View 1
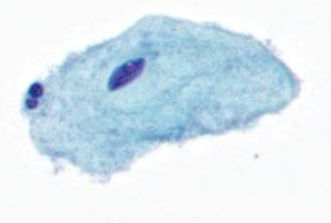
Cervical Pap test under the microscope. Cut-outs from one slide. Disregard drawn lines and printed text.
ASC-US.
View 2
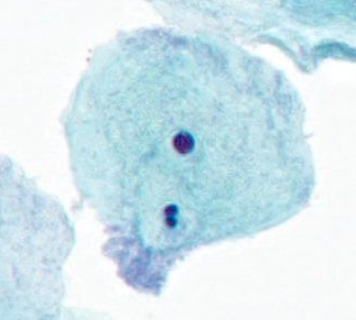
Superficial squamous cell(s). Category: normal cellular component.
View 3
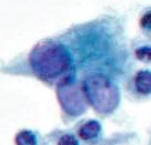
Seen here: endocervical cell(s) (category: normal cellular component).